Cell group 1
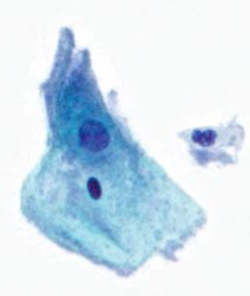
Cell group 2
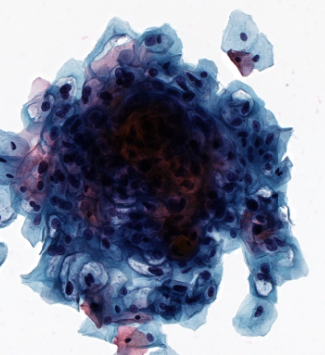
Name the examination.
Gynecologic cytology (Pap test).
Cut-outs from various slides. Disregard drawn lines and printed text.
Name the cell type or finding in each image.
Cell group 1: Gardnerella vaginalis
Cell group 2: LSIL